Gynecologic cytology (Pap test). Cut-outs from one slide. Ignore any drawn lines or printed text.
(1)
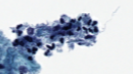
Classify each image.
The finding here is neutrophil(s).
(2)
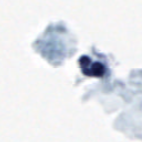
Interpretation: neutrophil(s).
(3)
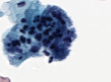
The finding here is neutrophil(s).
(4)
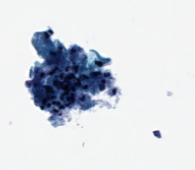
Neutrophil(s).